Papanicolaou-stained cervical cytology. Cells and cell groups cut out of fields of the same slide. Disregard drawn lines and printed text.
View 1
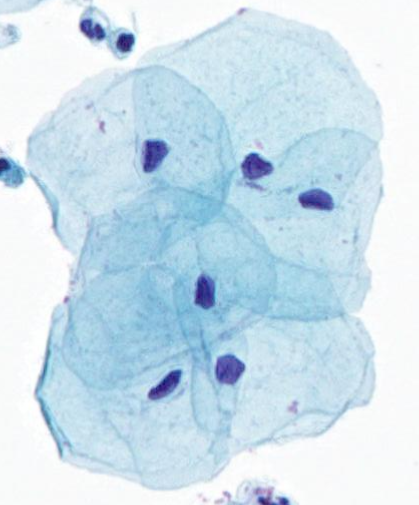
{"finding": "intermediate squamous cell(s)", "category": "normal cellular component"}
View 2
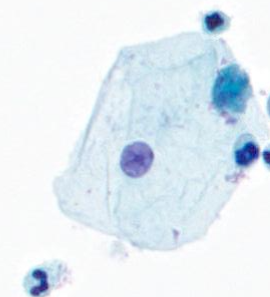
{"finding": "intermediate squamous cell(s)", "category": "normal cellular component"}
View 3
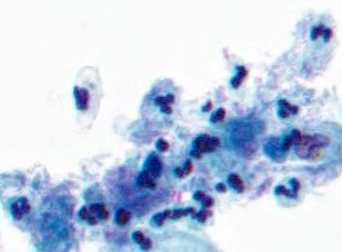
{"finding": "neutrophil(s)"}
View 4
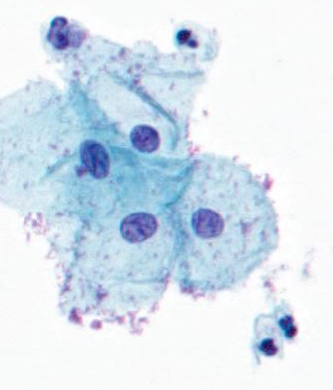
{"finding": "intermediate squamous cell(s)", "category": "normal cellular component"}
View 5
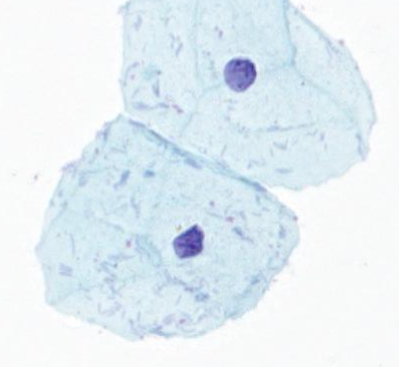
{"finding": "intermediate squamous cell(s)", "category": "normal cellular component"}
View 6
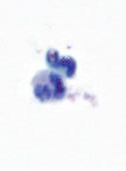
{"finding": "neutrophil(s)"}